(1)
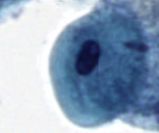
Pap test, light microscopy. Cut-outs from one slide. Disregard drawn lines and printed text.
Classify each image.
Seen here: squamous metaplasia (category: non-neoplastic finding).
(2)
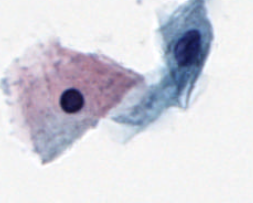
Superficial squamous cell(s).
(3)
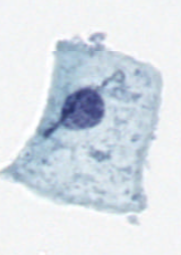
This shows intermediate squamous cell(s).
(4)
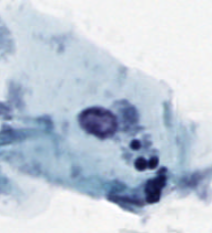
This shows intermediate squamous cell(s).
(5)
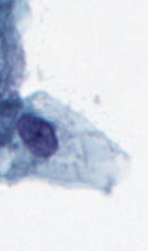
Intermediate squamous cell(s).